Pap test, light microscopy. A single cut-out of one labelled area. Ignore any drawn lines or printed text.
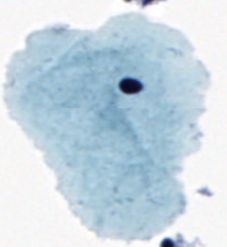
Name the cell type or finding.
Superficial squamous cell(s).